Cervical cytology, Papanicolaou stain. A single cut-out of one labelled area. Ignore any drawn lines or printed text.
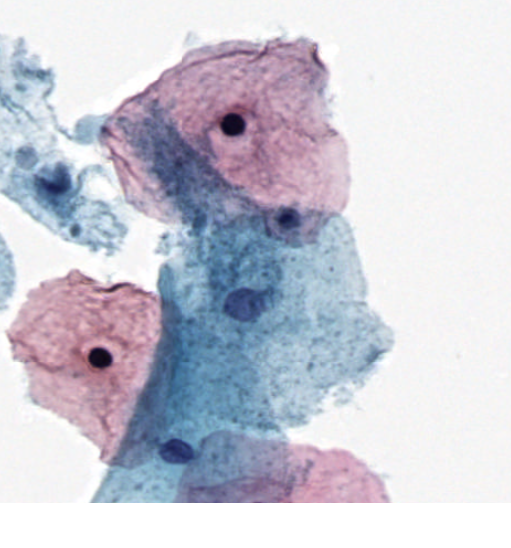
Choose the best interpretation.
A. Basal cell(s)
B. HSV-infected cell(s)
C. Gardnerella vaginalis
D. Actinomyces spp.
C. Gardnerella vaginalis